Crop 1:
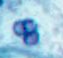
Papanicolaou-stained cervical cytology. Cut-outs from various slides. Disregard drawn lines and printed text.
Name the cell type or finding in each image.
This shows neutrophil(s).
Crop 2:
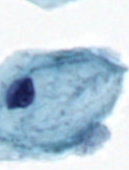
Interpretation: intermediate squamous cell(s).
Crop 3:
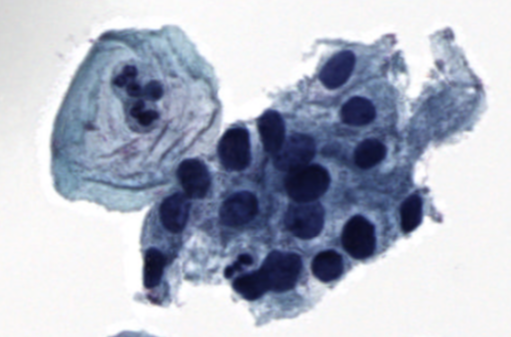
The finding here is atypical squamous cells, cannot exclude HSIL (ASC-H).
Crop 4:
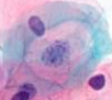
This shows atypical squamous cells of undetermined significance (ASC-US).